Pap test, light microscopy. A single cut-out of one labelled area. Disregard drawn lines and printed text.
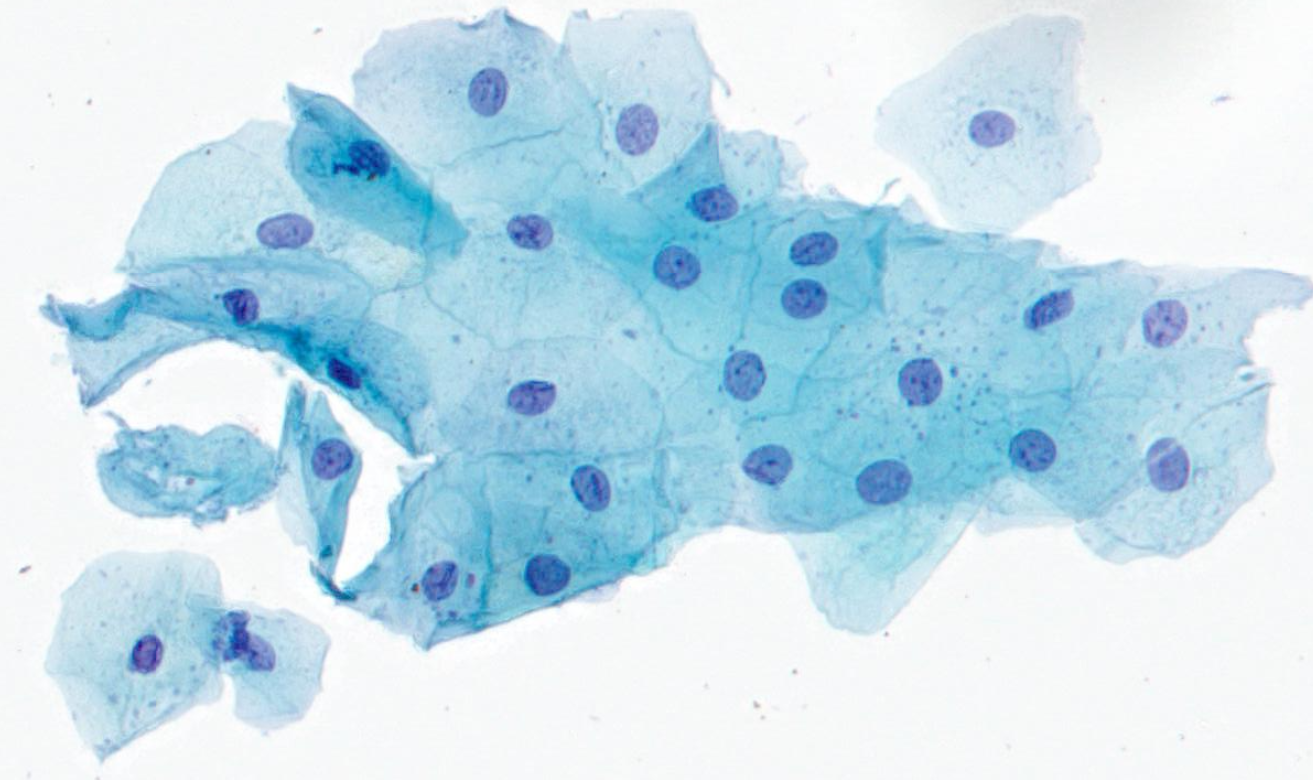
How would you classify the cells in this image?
Read as intermediate squamous cell(s).